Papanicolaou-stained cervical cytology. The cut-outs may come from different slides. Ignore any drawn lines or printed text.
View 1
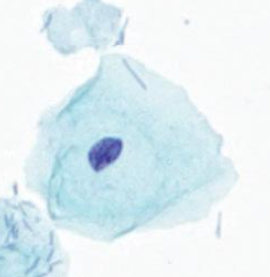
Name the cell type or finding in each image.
Seen here: superficial squamous cell(s) (category: normal cellular component).
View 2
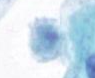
This shows Trichomonas vaginalis.
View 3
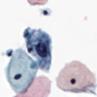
Interpretation: LSIL.
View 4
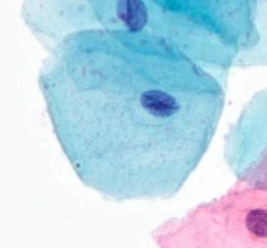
Interpretation: intermediate squamous cell(s).
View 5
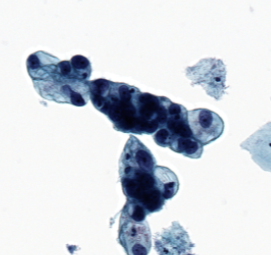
Endometrial cells.
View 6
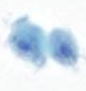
Trichomonas vaginalis. Category: organism.
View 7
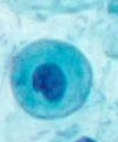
Atypical squamous cells, cannot exclude HSIL (ASC-H).
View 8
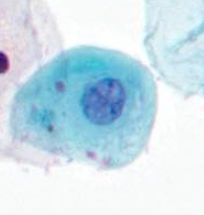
Interpretation: squamous metaplasia.